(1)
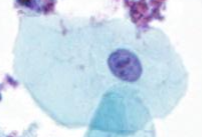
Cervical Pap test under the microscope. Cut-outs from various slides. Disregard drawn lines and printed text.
Finding: intermediate squamous cell(s)
Category: normal cellular component
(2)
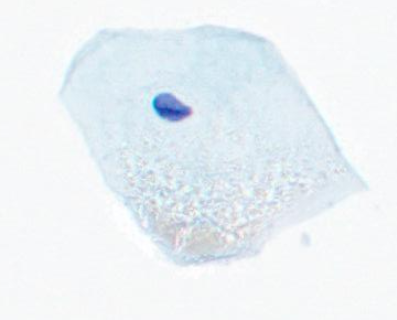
Finding: superficial squamous cell(s)
Category: normal cellular component
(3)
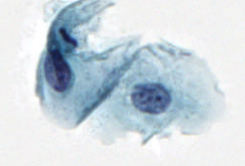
Finding: intermediate squamous cell(s)
Category: normal cellular component